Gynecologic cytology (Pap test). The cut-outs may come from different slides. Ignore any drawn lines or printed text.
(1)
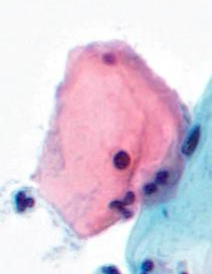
This shows superficial squamous cell(s).
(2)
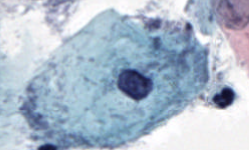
The finding here is intermediate squamous cell(s).
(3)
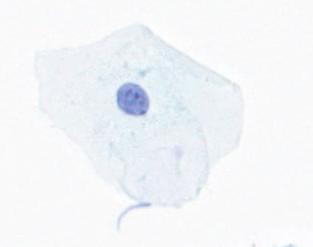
Intermediate squamous cell(s).